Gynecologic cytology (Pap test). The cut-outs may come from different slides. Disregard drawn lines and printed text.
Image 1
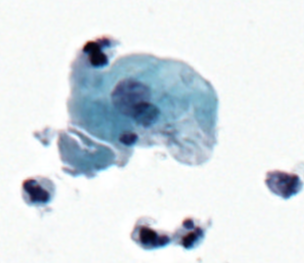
Seen here: intermediate squamous cell(s) (category: normal cellular component).
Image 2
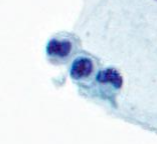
The finding here is polymorphonuclear neutrophil(s).